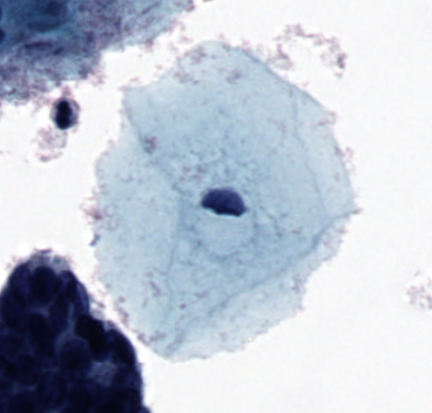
Cervical Pap test under the microscope.
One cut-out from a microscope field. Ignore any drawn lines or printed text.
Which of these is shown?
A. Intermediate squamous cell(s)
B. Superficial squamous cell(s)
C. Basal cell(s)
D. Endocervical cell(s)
A. Intermediate squamous cell(s)